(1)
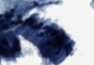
Gynecologic cytology (Pap test).
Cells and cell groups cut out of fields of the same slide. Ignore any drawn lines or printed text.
Read as endocervical glandular cell(s).
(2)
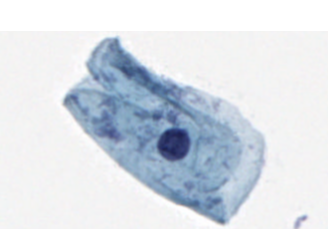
Intermediate squamous cell(s). Category: normal cellular component.
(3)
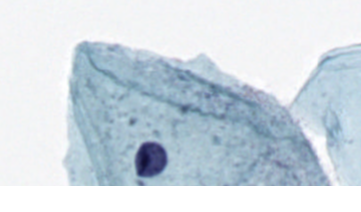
Interpretation: intermediate squamous cell(s).
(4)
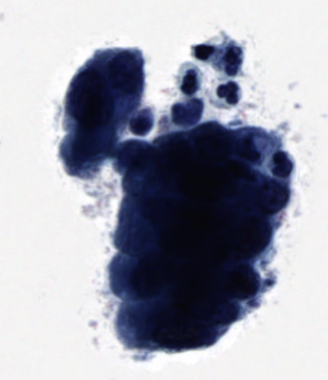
Endometrial cells.
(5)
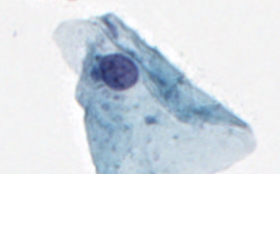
Seen here: intermediate squamous cell(s) (category: normal cellular component).